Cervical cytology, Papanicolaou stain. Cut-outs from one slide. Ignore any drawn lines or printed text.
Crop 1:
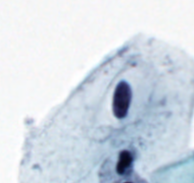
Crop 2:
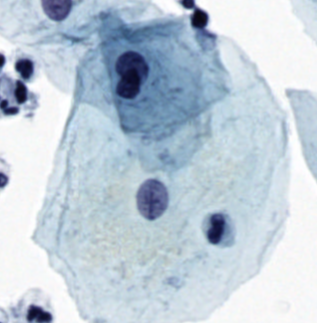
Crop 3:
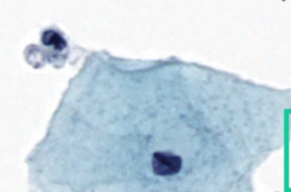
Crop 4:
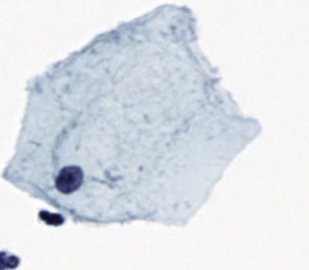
Crop 1: superficial squamous cell(s)
Crop 2: intermediate squamous cell(s)
Crop 3: intermediate squamous cell(s)
Crop 4: intermediate squamous cell(s)